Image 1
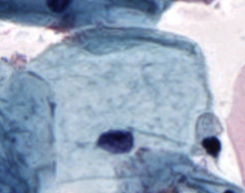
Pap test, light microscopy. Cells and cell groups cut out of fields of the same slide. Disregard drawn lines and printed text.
Finding: intermediate squamous cell(s)
Category: normal cellular component
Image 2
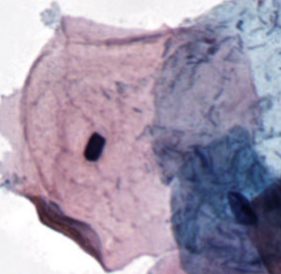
Finding: superficial squamous cell(s)
Category: normal cellular component
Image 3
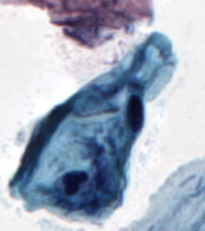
Finding: intermediate squamous cell(s)
Category: normal cellular component
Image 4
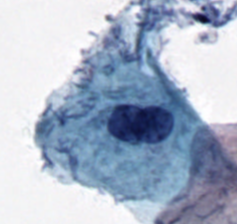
Finding: LSIL
Category: epithelial cell abnormality, squamous